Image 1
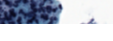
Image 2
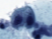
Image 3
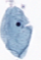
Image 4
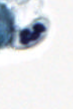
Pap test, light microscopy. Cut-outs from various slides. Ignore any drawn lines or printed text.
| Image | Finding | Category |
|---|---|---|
| 1 | polymorphonuclear neutrophil(s) | - |
| 2 | parabasal cell(s) | normal cellular component |
| 3 | superficial squamous cell(s) | normal cellular component |
| 4 | polymorphonuclear neutrophil(s) | - |